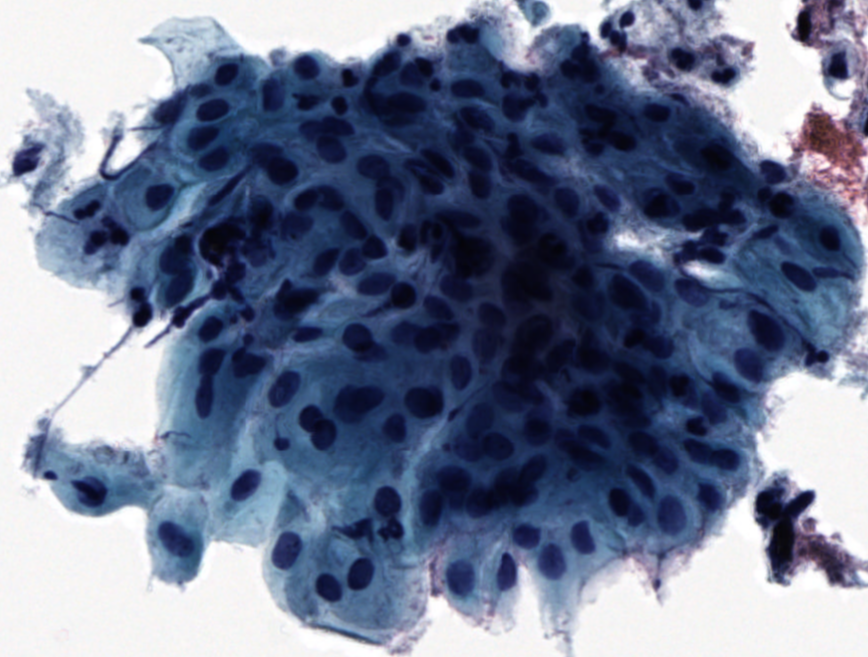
Gynecologic cytology (Pap test).
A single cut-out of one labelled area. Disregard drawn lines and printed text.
{"finding": "squamous metaplasia", "category": "non-neoplastic finding"}